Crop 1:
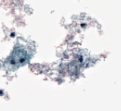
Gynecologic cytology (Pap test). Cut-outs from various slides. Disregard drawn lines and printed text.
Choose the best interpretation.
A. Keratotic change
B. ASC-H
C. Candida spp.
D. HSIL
C. Candida spp.
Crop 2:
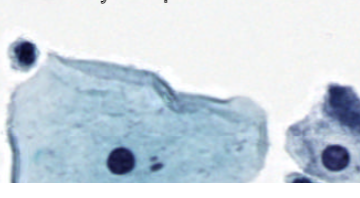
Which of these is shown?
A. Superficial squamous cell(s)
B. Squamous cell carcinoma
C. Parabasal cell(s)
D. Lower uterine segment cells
A. Superficial squamous cell(s)
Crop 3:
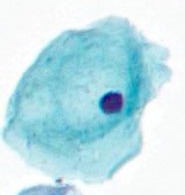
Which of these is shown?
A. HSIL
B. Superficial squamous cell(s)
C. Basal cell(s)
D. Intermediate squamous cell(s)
B. Superficial squamous cell(s)